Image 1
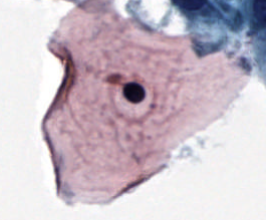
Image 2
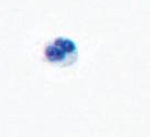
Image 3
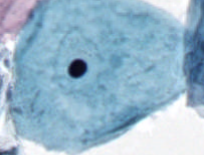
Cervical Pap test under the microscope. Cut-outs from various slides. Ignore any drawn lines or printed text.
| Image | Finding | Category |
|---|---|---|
| 1 | superficial squamous cell(s) | normal cellular component |
| 2 | polymorphonuclear neutrophil(s) | - |
| 3 | superficial squamous cell(s) | normal cellular component |